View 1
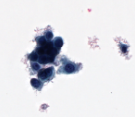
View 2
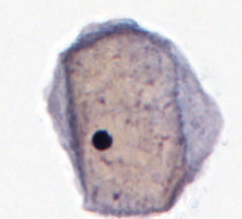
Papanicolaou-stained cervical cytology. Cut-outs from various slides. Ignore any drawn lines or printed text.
View 1: ASC-H
View 2: superficial squamous cell(s)